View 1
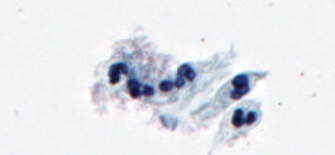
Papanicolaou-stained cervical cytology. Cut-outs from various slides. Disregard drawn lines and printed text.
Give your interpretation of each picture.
This shows polymorphonuclear neutrophil(s).
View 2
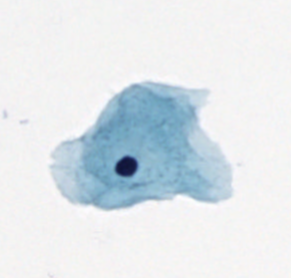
Interpretation: superficial squamous cell(s).
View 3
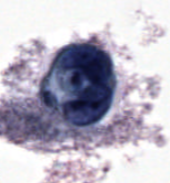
The finding here is endocervical adenocarcinoma.
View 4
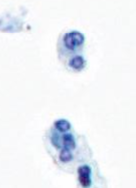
Read as polymorphonuclear neutrophil(s).
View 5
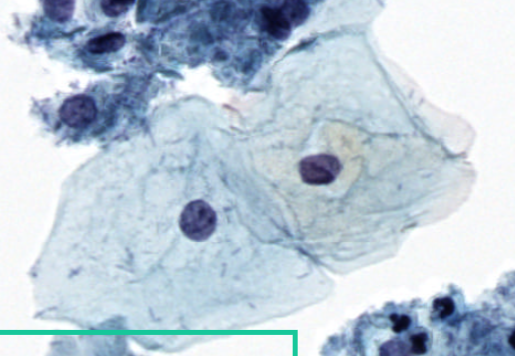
Interpretation: intermediate squamous cell(s).
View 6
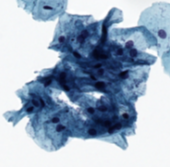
Seen here: intermediate squamous cell(s) (category: normal cellular component).